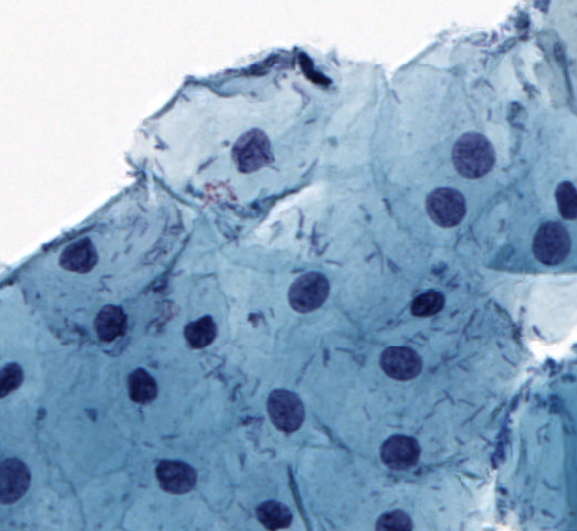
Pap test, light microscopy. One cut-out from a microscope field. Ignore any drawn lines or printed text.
{"finding": "intermediate squamous cell(s)", "category": "normal cellular component"}